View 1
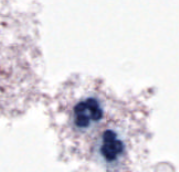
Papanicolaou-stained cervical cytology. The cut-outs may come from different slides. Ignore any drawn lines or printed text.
Interpretation: polymorphonuclear neutrophil(s).
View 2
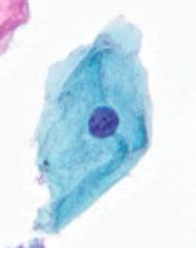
Read as intermediate squamous cell(s).
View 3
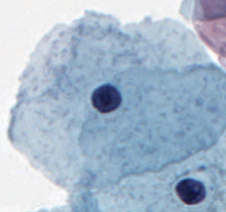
Seen here: intermediate squamous cell(s) (category: normal cellular component).
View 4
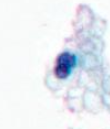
Interpretation: polymorphonuclear neutrophil(s).
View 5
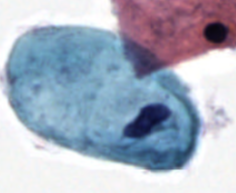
Atypical squamous cells of undetermined significance (ASC-US).